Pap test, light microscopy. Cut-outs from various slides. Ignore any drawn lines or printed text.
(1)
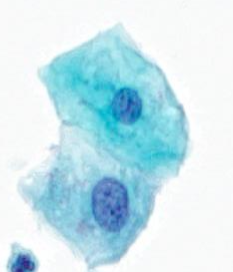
Finding: intermediate squamous cell(s)
Category: normal cellular component
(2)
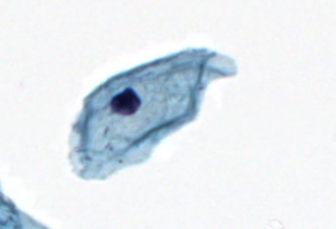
Finding: intermediate squamous cell(s)
Category: normal cellular component